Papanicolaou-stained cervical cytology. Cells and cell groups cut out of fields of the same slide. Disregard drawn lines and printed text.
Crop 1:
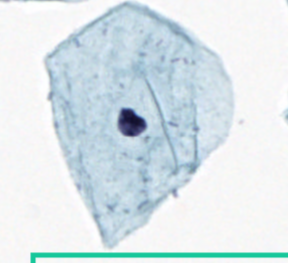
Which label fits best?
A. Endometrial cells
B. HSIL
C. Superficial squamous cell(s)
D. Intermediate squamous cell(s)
D. Intermediate squamous cell(s)
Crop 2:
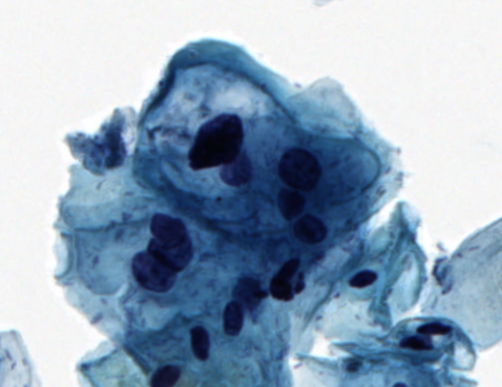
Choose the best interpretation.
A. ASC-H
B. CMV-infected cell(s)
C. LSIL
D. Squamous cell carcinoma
C. LSIL